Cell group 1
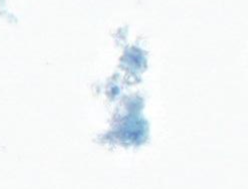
Papanicolaou-stained cervical cytology.
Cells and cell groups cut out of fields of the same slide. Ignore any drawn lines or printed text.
{"finding": "Trichomonas vaginalis", "category": "organism"}
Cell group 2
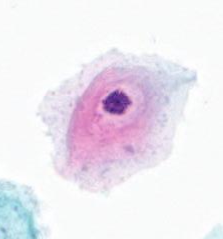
{"finding": "squamous cell(s) with a perinuclear halo"}
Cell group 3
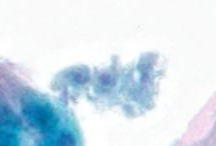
{"finding": "Trichomonas vaginalis", "category": "organism"}
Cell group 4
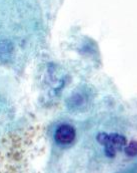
{"finding": "Trichomonas vaginalis", "category": "organism"}